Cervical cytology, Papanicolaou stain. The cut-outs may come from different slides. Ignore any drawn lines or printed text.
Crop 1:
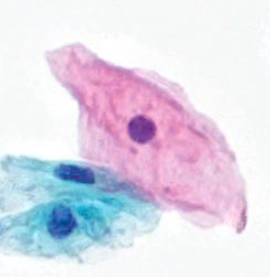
Read as atypical squamous cells of undetermined significance (ASC-US).
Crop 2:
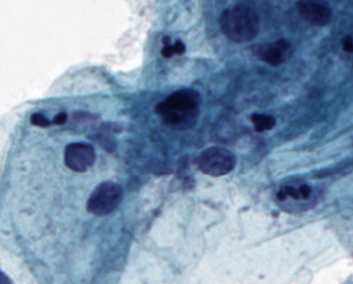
Seen here: atypical squamous cells of undetermined significance (ASC-US) (category: epithelial cell abnormality, squamous).
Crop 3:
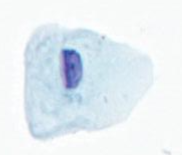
Interpretation: intermediate squamous cell(s).
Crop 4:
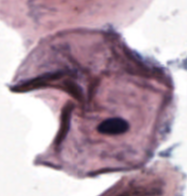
Superficial squamous cell(s). Category: normal cellular component.